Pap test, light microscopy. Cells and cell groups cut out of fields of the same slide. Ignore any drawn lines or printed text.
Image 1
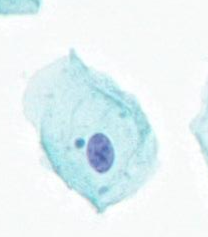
Intermediate squamous cell(s). Category: normal cellular component.
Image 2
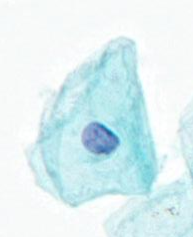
Intermediate squamous cell(s).
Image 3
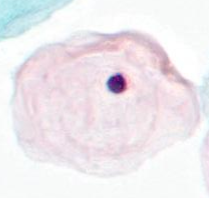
Superficial squamous cell(s). Category: normal cellular component.
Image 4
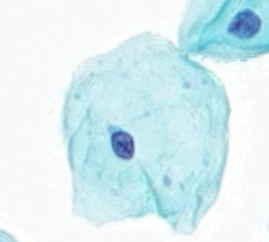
Seen here: intermediate squamous cell(s) (category: normal cellular component).